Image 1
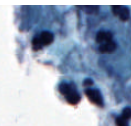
Pap test, light microscopy.
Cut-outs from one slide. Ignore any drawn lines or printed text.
The finding here is neutrophil(s).
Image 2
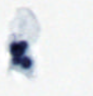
Read as neutrophil(s).
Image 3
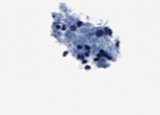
Read as neutrophil(s).
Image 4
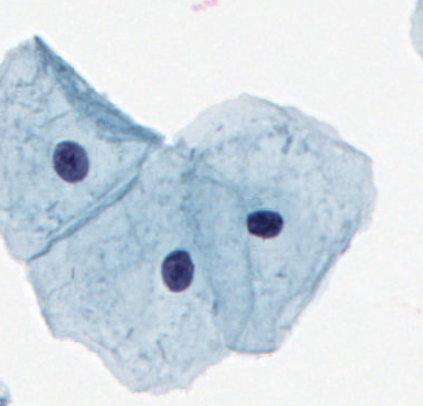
Seen here: intermediate squamous cell(s) (category: normal cellular component).
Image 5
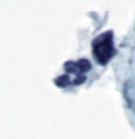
This shows neutrophil(s).